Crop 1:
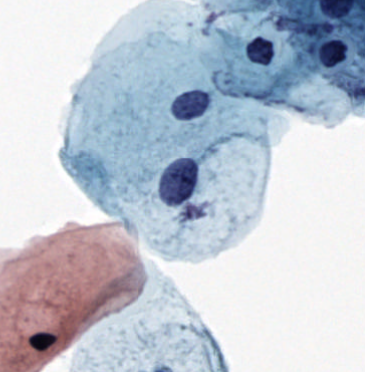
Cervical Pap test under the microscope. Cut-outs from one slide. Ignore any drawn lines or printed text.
This shows intermediate squamous cell(s).
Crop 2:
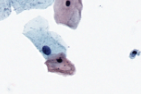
Interpretation: intermediate squamous cell(s).
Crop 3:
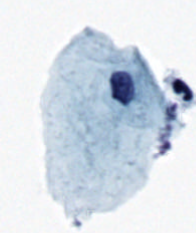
This shows intermediate squamous cell(s).
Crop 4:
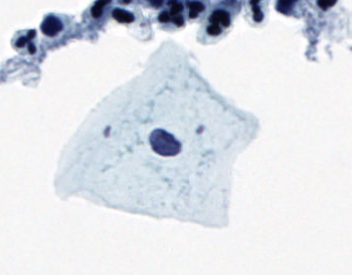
Seen here: superficial squamous cell(s) (category: normal cellular component).
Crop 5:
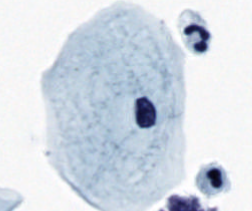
Superficial squamous cell(s). Category: normal cellular component.
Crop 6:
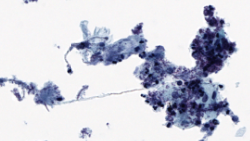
Polymorphonuclear neutrophil(s).